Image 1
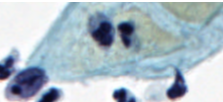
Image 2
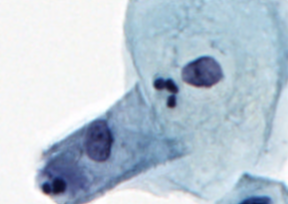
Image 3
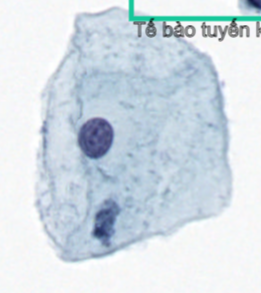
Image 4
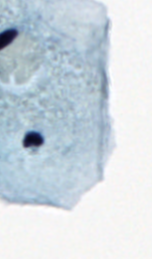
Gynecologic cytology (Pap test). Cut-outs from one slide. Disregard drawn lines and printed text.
{"image_1": "superficial squamous cell(s)", "image_2": "intermediate squamous cell(s)", "image_3": "intermediate squamous cell(s)", "image_4": "superficial squamous cell(s)"}